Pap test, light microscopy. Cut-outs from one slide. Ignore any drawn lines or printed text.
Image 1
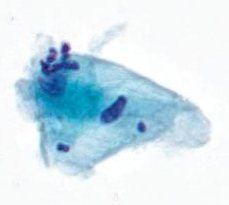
Seen here: intermediate squamous cell(s) (category: normal cellular component).
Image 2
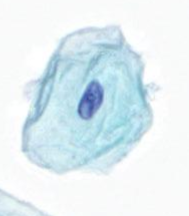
Intermediate squamous cell(s).
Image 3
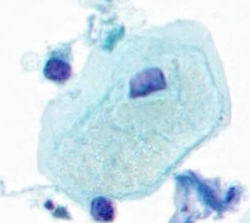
Intermediate squamous cell(s).
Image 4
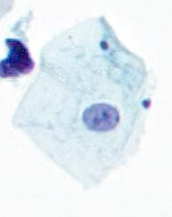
Read as intermediate squamous cell(s).